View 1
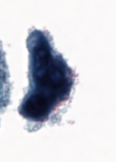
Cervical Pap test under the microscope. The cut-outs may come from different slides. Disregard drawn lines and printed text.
Finding: cellular changes consistent with herpes simplex virus
Category: organism
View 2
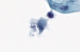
Finding: Trichomonas vaginalis
Category: organism
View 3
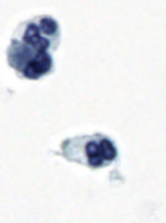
Finding: neutrophil(s)
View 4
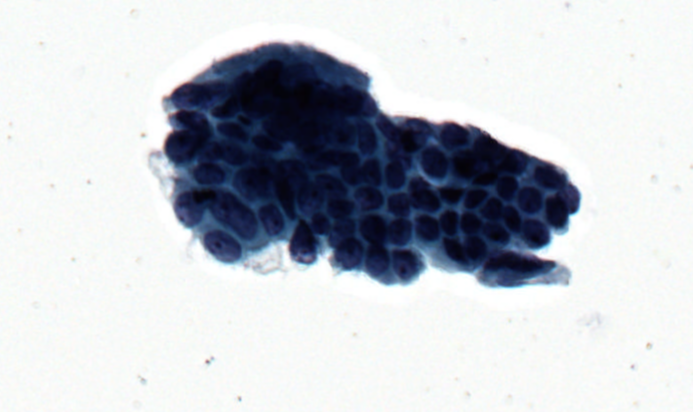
Finding: endocervical cell(s)
Category: normal cellular component
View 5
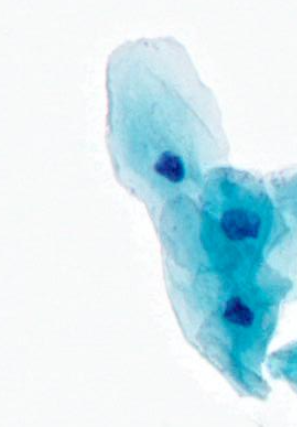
Finding: superficial squamous cell(s)
Category: normal cellular component
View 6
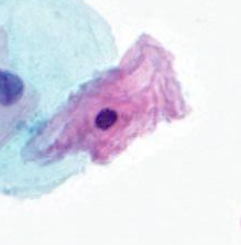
Finding: superficial squamous cell(s)
Category: normal cellular component
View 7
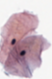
Finding: superficial squamous cell(s)
Category: normal cellular component
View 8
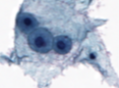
Finding: parabasal cell(s)
Category: normal cellular component